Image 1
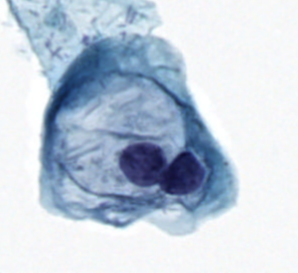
Cervical Pap test under the microscope.
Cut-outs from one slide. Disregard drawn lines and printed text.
{"finding": "LSIL", "category": "epithelial cell abnormality, squamous"}
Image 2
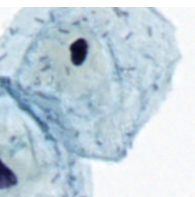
{"finding": "superficial squamous cell(s)", "category": "normal cellular component"}
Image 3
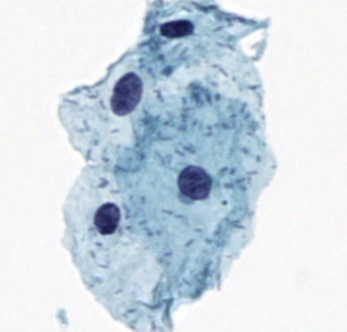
{"finding": "intermediate squamous cell(s)", "category": "normal cellular component"}
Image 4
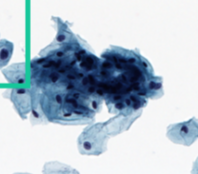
{"finding": "squamous cell(s) with repair", "category": "non-neoplastic finding"}
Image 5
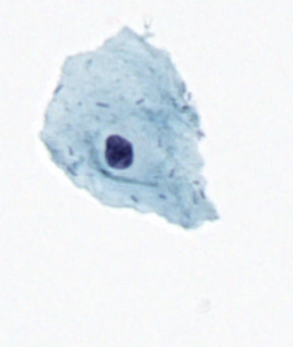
{"finding": "intermediate squamous cell(s)", "category": "normal cellular component"}
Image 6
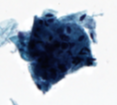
{"finding": "squamous cell(s) with repair", "category": "non-neoplastic finding"}